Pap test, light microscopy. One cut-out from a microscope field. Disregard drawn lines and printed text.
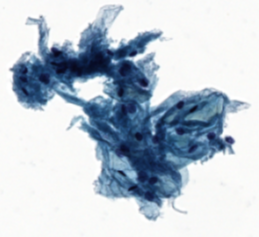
{"finding": "Gardnerella vaginalis", "category": "organism"}